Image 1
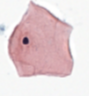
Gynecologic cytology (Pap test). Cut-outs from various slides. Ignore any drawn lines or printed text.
Seen here: superficial squamous cell(s) (category: normal cellular component).
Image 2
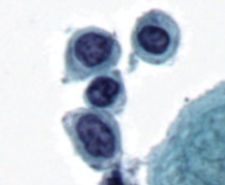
This shows high-grade squamous intraepithelial lesion (HSIL).
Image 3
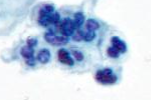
Interpretation: polymorphonuclear neutrophil(s).
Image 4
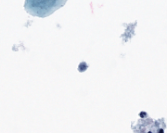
Seen here: Trichomonas vaginalis (category: organism).
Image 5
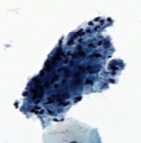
Interpretation: polymorphonuclear neutrophil(s).